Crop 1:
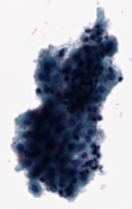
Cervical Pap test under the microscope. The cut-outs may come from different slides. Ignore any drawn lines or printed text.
Parabasal cell(s).
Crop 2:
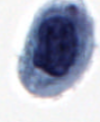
Interpretation: HSIL.
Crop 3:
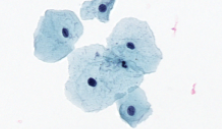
Read as intermediate squamous cell(s).
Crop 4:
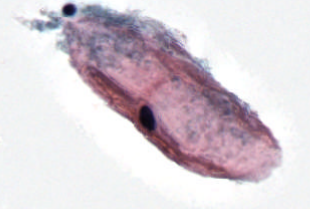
Seen here: superficial squamous cell(s) (category: normal cellular component).
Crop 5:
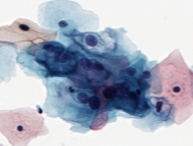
Seen here: atypical squamous cells of undetermined significance (ASC-US) (category: epithelial cell abnormality, squamous).